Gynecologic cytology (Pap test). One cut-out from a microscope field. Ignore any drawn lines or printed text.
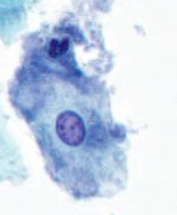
Shift in flora suggestive of bacterial vaginosis.